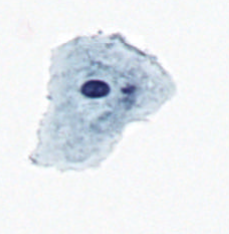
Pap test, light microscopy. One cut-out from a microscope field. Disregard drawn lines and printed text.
{"finding": "intermediate squamous cell(s)", "category": "normal cellular component"}